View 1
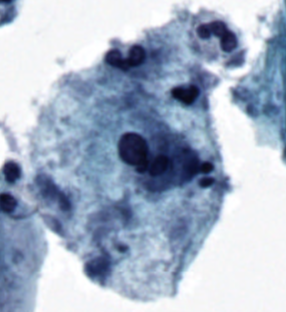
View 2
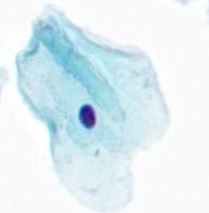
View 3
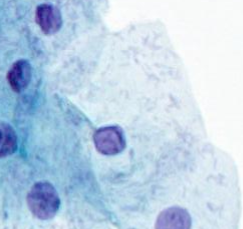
Papanicolaou-stained cervical cytology.
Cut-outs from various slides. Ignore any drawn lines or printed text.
View 1: superficial squamous cell(s)
View 2: superficial squamous cell(s)
View 3: low-grade squamous intraepithelial lesion (LSIL)